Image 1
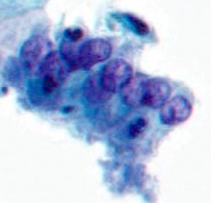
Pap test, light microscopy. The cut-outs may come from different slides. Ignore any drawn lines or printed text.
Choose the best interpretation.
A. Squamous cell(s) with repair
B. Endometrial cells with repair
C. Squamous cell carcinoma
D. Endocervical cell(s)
D. Endocervical cell(s)
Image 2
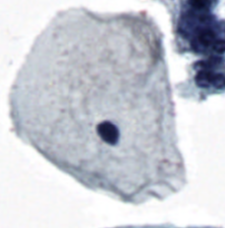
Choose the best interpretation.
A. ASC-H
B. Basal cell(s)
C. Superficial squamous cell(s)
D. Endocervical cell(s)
C. Superficial squamous cell(s)